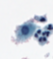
Cervical Pap test under the microscope.
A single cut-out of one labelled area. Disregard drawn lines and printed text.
Interpretation: squamous metaplasia.